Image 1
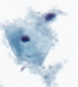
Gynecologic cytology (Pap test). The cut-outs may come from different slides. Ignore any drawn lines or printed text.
Interpretation: superficial squamous cell(s).
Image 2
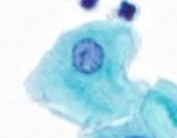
Read as intermediate squamous cell(s).
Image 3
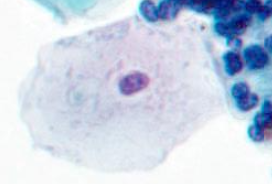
Interpretation: superficial squamous cell(s).
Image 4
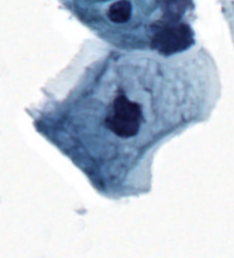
Seen here: superficial squamous cell(s) (category: normal cellular component).
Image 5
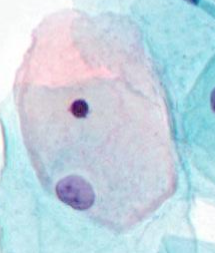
Seen here: superficial squamous cell(s) (category: normal cellular component).
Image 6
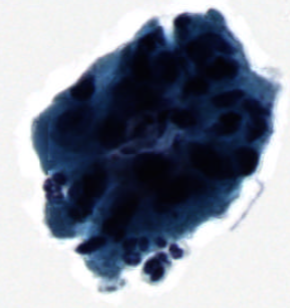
Interpretation: squamous cell(s) with repair.